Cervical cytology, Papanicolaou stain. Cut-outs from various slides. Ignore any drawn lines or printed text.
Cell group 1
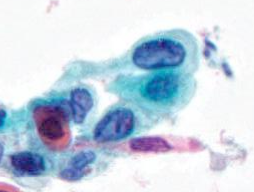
Seen here: squamous cell carcinoma (category: epithelial cell abnormality, squamous).
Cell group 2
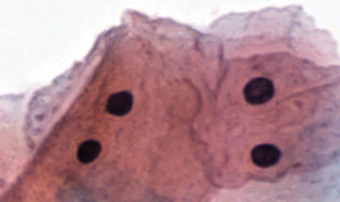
Seen here: superficial squamous cell(s) (category: normal cellular component).
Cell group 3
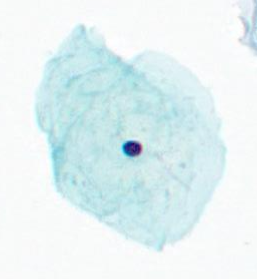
Superficial squamous cell(s).